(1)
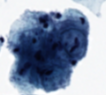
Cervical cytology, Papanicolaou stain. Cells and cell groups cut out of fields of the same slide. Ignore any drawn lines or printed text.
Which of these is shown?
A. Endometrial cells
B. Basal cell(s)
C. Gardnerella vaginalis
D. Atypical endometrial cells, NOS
C. Gardnerella vaginalis
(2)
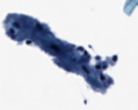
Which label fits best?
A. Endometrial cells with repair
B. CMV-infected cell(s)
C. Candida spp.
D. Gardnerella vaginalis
D. Gardnerella vaginalis
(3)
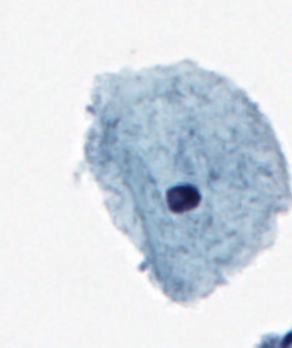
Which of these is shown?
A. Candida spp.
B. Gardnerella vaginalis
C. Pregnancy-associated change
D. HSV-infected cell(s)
B. Gardnerella vaginalis